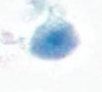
Pap test, light microscopy.
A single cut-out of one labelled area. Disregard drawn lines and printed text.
Finding: Trichomonas vaginalis
Category: organism